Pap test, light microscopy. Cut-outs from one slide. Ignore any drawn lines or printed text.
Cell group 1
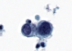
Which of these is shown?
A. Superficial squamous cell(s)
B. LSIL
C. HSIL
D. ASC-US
C. HSIL
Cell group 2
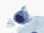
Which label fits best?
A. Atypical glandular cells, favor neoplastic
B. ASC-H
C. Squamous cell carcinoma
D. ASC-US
B. ASC-H